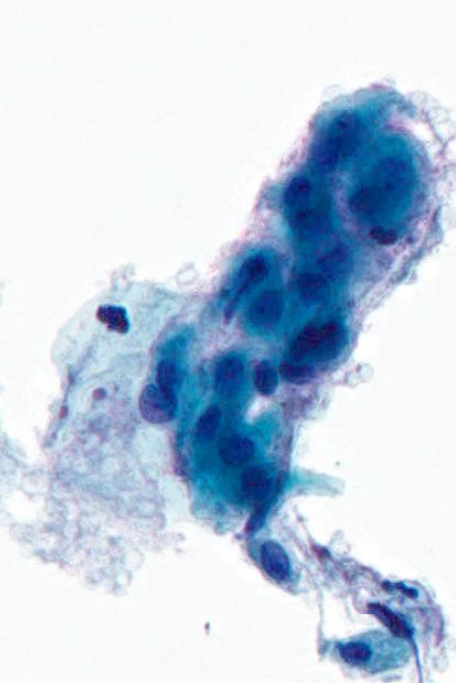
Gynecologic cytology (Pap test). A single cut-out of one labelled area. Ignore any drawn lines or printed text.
Finding: squamous metaplasia
Category: non-neoplastic finding